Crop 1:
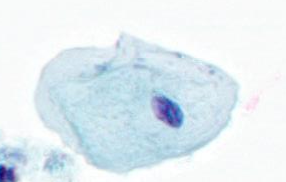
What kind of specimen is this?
Papanicolaou-stained cervical cytology.
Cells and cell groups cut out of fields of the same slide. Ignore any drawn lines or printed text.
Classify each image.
Read as intermediate squamous cell(s).
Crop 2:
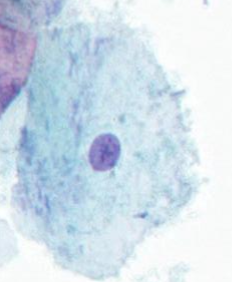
Intermediate squamous cell(s).
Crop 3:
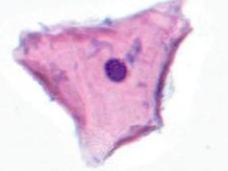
Read as superficial squamous cell(s).
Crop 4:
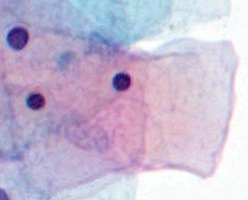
This shows superficial squamous cell(s).